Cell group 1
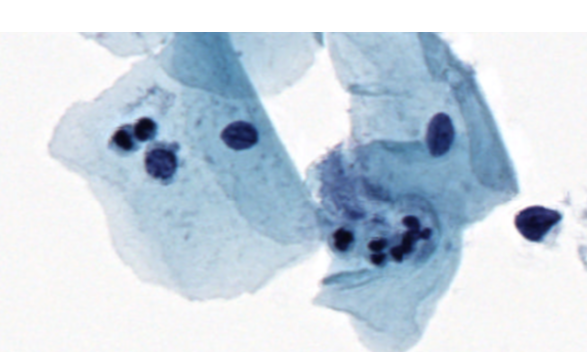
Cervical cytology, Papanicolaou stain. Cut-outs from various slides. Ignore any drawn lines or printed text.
{"finding": "intermediate squamous cell(s)", "category": "normal cellular component"}
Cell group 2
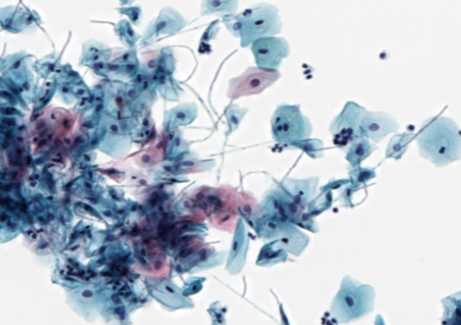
{"finding": "Candida spp.", "category": "organism"}
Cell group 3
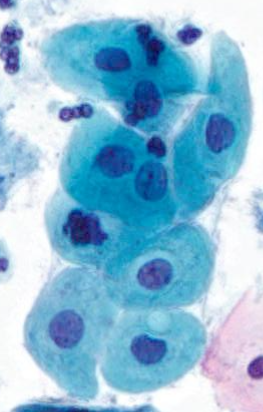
{"finding": "squamous metaplasia", "category": "non-neoplastic finding"}
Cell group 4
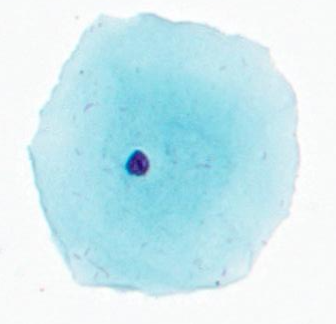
{"finding": "superficial squamous cell(s)", "category": "normal cellular component"}
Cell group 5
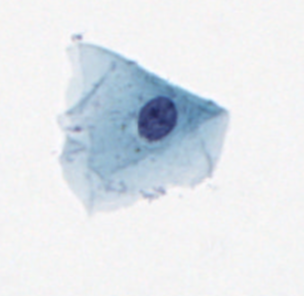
{"finding": "intermediate squamous cell(s)", "category": "normal cellular component"}